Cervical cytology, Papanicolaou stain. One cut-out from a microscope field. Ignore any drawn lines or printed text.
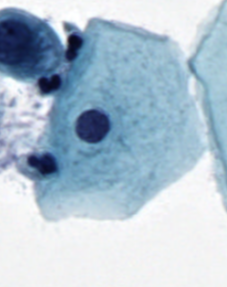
Interpretation: intermediate squamous cell(s).